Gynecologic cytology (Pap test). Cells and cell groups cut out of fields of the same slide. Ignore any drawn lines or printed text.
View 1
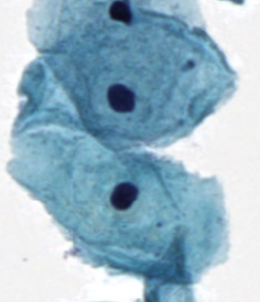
Seen here: intermediate squamous cell(s) (category: normal cellular component).
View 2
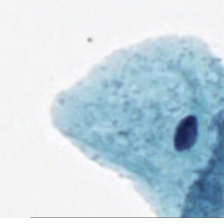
Intermediate squamous cell(s).
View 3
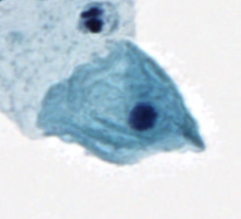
Seen here: intermediate squamous cell(s) (category: normal cellular component).